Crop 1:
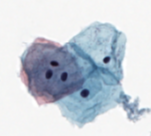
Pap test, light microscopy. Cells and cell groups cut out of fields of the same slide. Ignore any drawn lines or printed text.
{"finding": "superficial squamous cell(s)", "category": "normal cellular component"}
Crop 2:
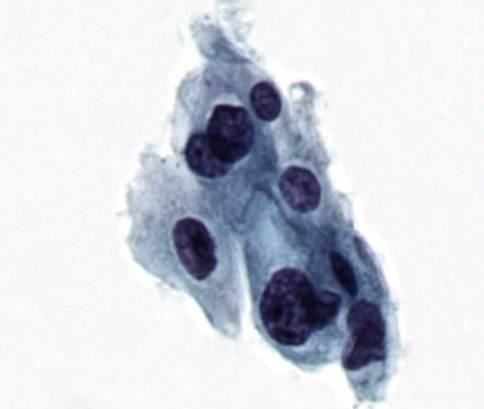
{"finding": "HSIL", "category": "epithelial cell abnormality, squamous"}
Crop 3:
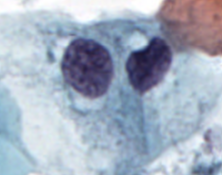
{"finding": "LSIL", "category": "epithelial cell abnormality, squamous"}
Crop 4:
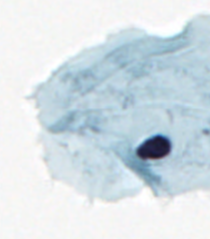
{"finding": "superficial squamous cell(s)", "category": "normal cellular component"}